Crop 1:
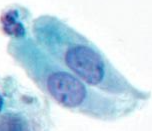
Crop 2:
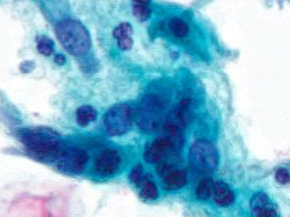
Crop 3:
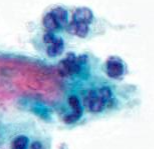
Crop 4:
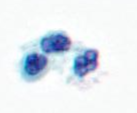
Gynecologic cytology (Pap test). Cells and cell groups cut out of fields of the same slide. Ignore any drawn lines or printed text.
Crop 1: endocervical cell(s)
Crop 2: endocervical cells with repair
Crop 3: neutrophil(s)
Crop 4: neutrophil(s)